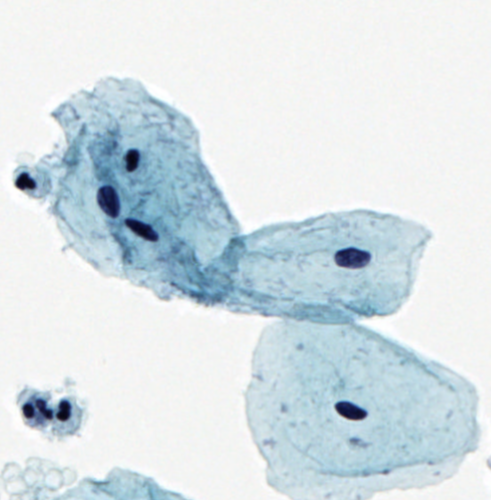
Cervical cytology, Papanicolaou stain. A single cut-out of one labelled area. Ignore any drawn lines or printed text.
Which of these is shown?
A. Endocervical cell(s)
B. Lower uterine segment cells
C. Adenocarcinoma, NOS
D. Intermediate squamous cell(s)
D. Intermediate squamous cell(s)